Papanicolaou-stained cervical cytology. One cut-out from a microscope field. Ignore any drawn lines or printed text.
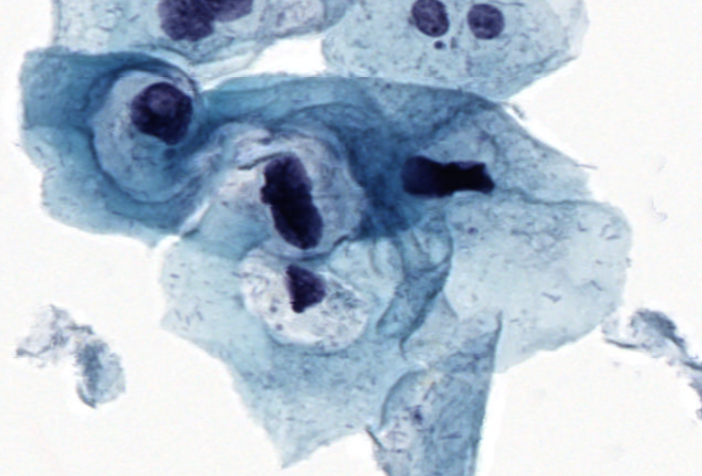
Seen here: low-grade squamous intraepithelial lesion (LSIL) (category: epithelial cell abnormality, squamous).